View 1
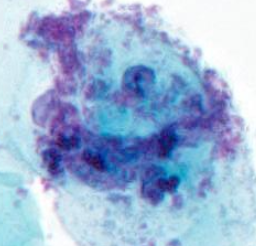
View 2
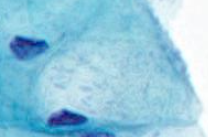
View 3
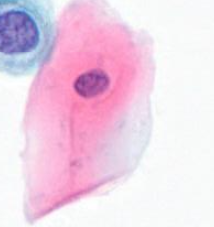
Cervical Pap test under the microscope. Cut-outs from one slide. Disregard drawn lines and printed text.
View 1: shift in flora suggestive of bacterial vaginosis
View 2: superficial squamous cell(s)
View 3: keratotic change